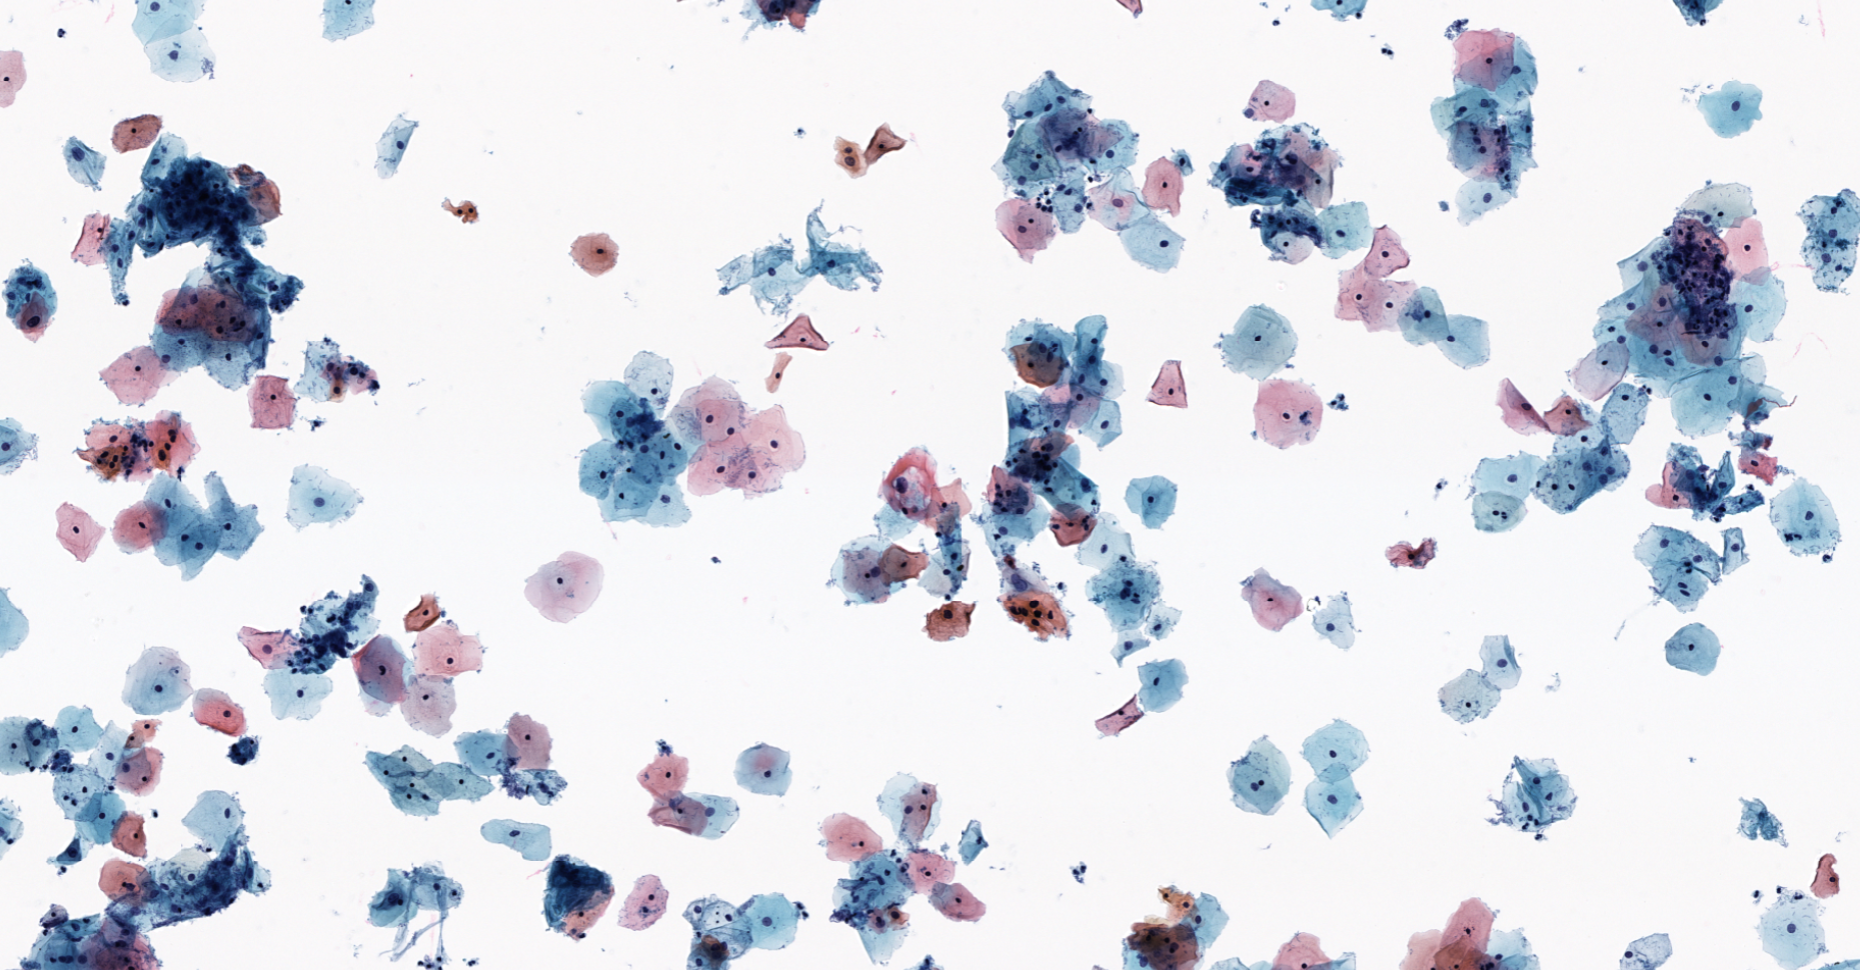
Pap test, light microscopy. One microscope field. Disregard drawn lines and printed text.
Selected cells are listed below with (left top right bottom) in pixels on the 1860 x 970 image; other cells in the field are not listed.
Low-grade squamous intraepithelial lesion (LSIL) at (852 425 994 547)